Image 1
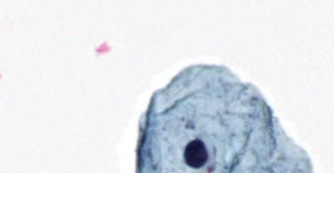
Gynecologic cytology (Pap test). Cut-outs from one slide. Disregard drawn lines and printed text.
Finding: intermediate squamous cell(s)
Category: normal cellular component
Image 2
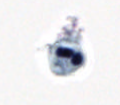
Finding: polymorphonuclear neutrophil(s)
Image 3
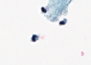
Finding: polymorphonuclear neutrophil(s)